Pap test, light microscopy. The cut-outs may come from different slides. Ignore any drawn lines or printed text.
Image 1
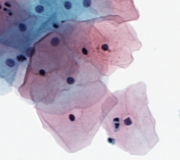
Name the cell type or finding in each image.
Seen here: superficial squamous cell(s) (category: normal cellular component).
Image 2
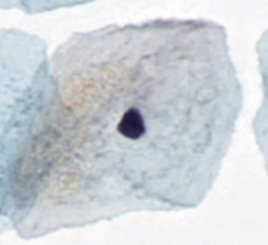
The finding here is superficial squamous cell(s).
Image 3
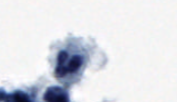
This shows polymorphonuclear neutrophil(s).
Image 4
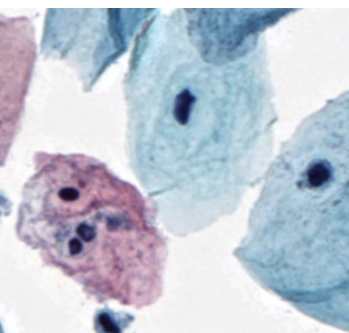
The finding here is superficial squamous cell(s).
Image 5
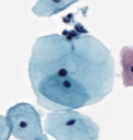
Read as intermediate squamous cell(s).
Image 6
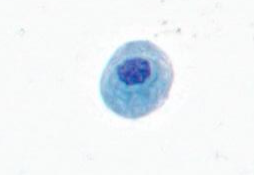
Parabasal cell(s). Category: normal cellular component.
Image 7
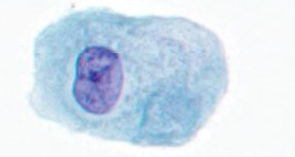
The finding here is LSIL.
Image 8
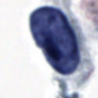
The finding here is high-grade squamous intraepithelial lesion (HSIL).